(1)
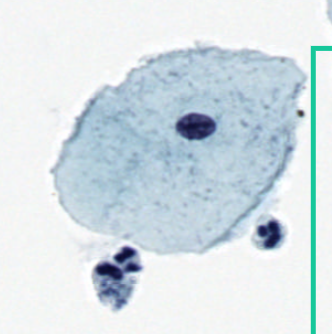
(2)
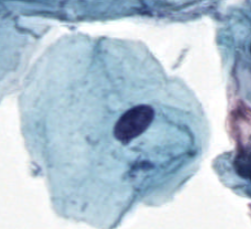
Gynecologic cytology (Pap test).
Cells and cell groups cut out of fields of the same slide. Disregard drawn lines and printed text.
Image 1: intermediate squamous cell(s)
Image 2: intermediate squamous cell(s)